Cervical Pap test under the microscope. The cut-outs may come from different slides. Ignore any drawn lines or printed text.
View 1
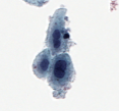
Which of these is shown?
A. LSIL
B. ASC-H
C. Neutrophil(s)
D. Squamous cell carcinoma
B. ASC-H
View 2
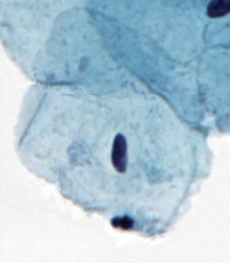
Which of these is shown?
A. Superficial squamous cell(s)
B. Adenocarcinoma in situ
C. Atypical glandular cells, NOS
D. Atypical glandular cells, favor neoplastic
A. Superficial squamous cell(s)